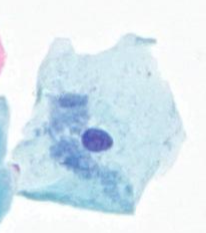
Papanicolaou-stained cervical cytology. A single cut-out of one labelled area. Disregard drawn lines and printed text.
Interpretation: intermediate squamous cell(s).